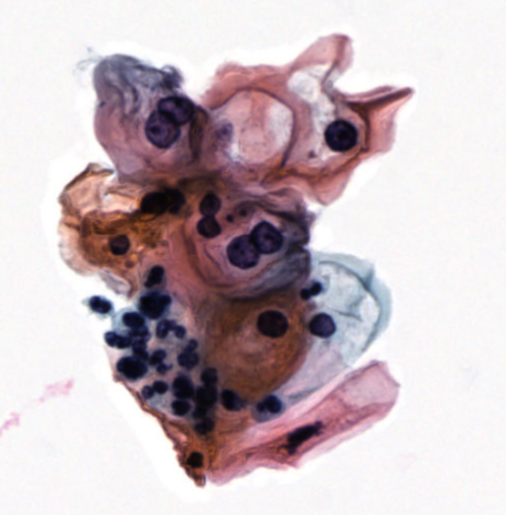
Gynecologic cytology (Pap test).
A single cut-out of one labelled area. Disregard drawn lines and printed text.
Finding: LSIL
Category: epithelial cell abnormality, squamous